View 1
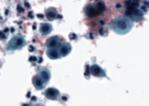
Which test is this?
Cervical Pap test under the microscope.
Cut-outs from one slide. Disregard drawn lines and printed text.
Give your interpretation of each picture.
Seen here: parabasal cell(s) (category: normal cellular component).
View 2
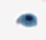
Parabasal cell(s).
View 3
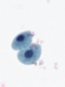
The finding here is parabasal cell(s).
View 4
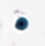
Read as basal cell(s).
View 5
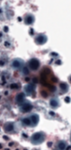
Parabasal cell(s).